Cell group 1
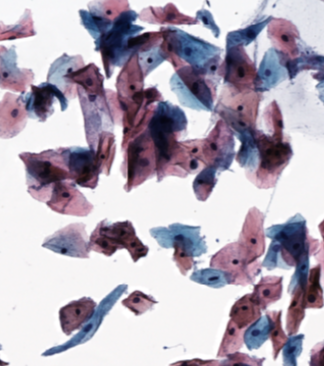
Gynecologic cytology (Pap test).
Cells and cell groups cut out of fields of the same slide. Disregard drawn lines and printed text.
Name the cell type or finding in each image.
Candida spp.
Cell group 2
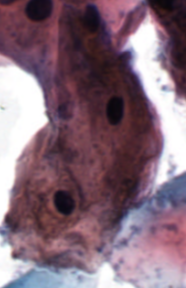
This shows superficial squamous cell(s).
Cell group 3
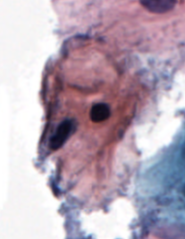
Seen here: superficial squamous cell(s) (category: normal cellular component).
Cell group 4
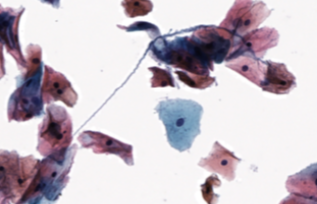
Candida spp.